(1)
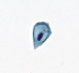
Papanicolaou-stained cervical cytology.
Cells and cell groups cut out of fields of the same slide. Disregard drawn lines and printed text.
This shows squamous metaplasia.
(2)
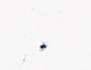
Read as polymorphonuclear neutrophil(s).
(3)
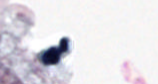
Read as polymorphonuclear neutrophil(s).
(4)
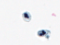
The finding here is polymorphonuclear neutrophil(s).